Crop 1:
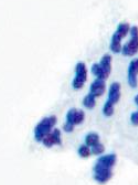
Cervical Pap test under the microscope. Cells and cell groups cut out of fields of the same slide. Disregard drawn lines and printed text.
Read as neutrophil(s).
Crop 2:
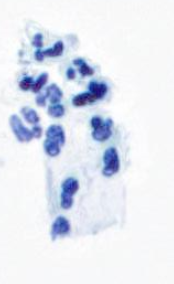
The finding here is neutrophil(s).
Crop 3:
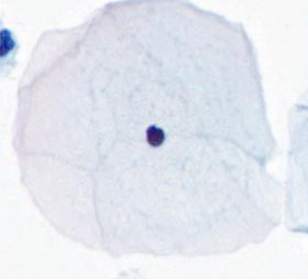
Superficial squamous cell(s). Category: normal cellular component.
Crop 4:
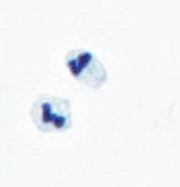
Neutrophil(s).
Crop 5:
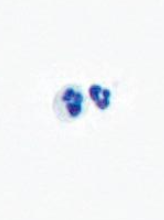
This shows neutrophil(s).